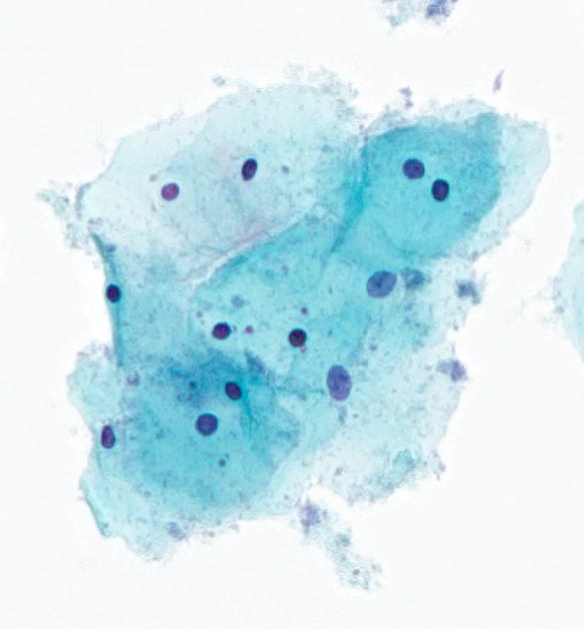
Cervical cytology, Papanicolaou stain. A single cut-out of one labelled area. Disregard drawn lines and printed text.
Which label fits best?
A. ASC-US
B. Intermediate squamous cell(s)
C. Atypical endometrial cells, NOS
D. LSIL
B. Intermediate squamous cell(s)